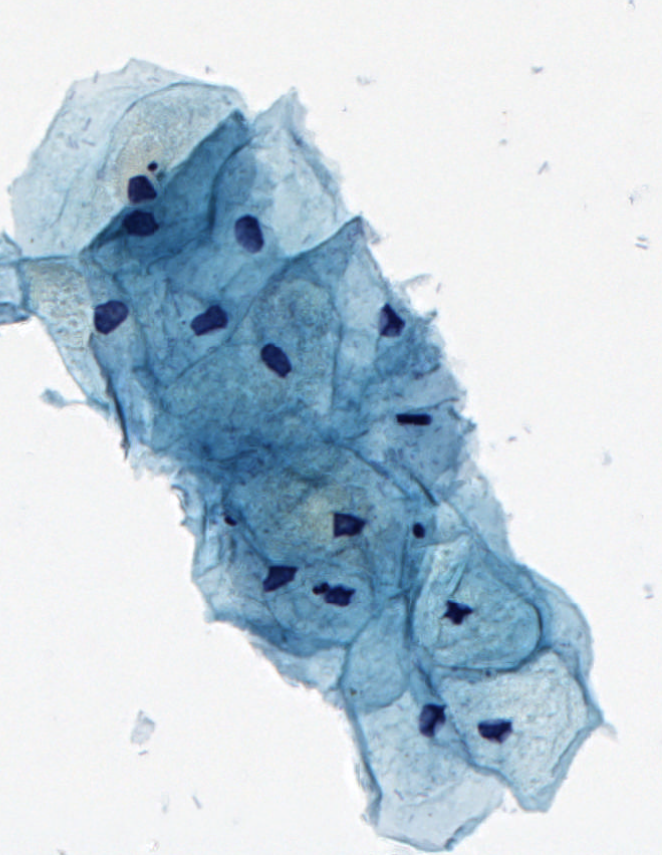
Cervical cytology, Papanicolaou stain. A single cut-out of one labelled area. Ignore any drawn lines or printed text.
Read as intermediate squamous cell(s).